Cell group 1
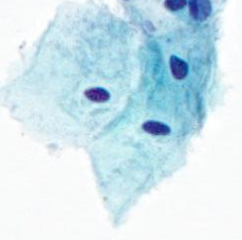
Pap test, light microscopy.
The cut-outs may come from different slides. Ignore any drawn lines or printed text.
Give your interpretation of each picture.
Seen here: intermediate squamous cell(s) (category: normal cellular component).
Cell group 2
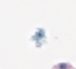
Seen here: Trichomonas vaginalis (category: organism).